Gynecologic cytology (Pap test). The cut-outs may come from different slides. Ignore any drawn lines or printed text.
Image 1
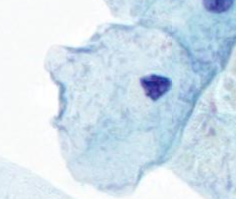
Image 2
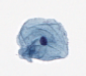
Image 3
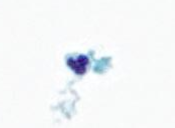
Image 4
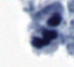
{"image_1": "ASC-US", "image_2": "intermediate squamous cell(s)", "image_3": "neutrophil(s)", "image_4": "neutrophil(s)"}